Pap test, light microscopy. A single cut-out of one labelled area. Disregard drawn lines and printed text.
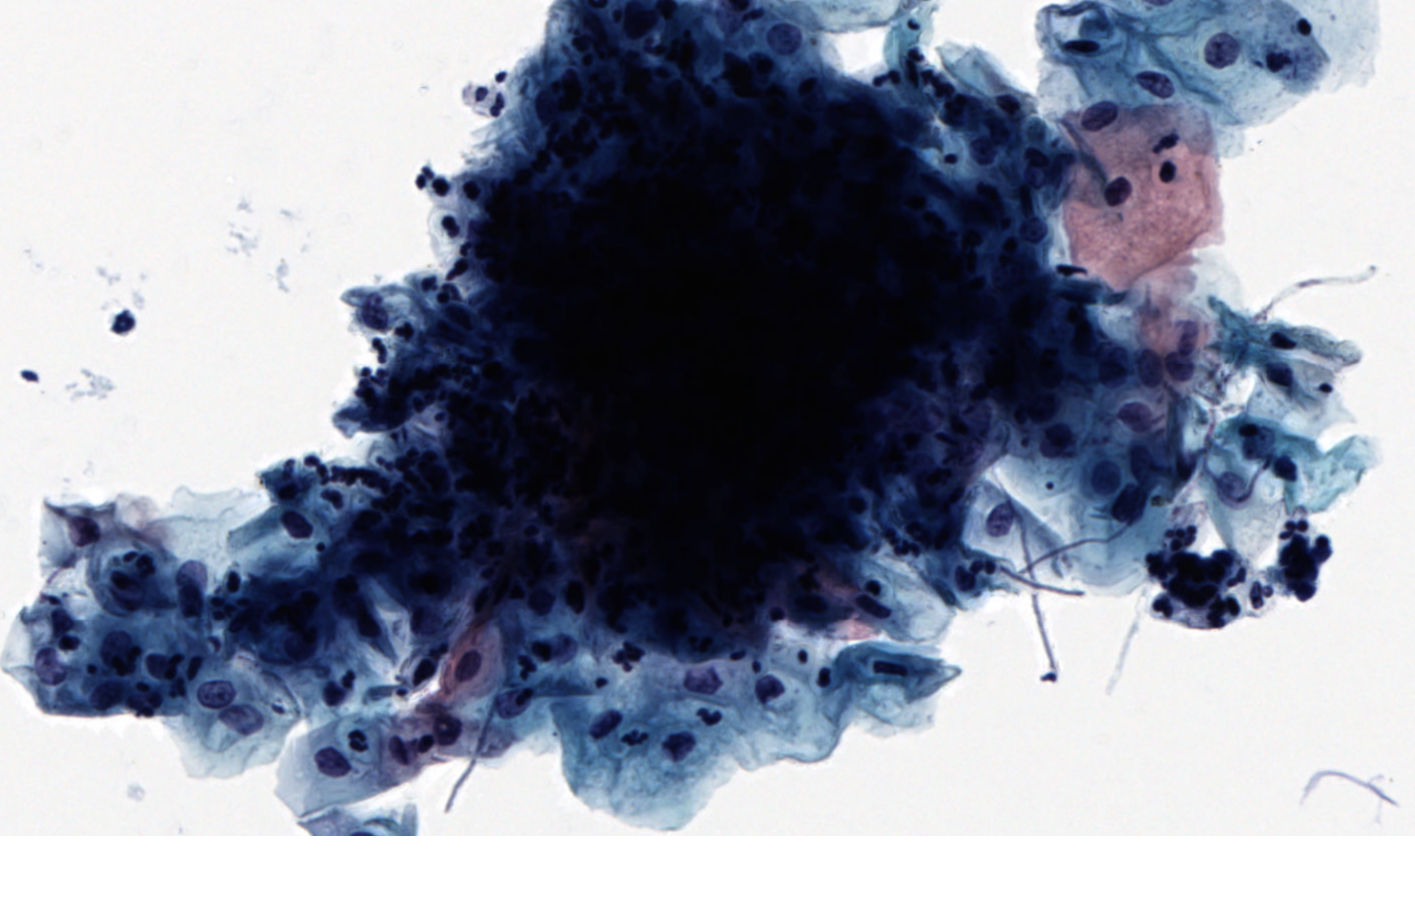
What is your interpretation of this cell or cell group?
Interpretation: Candida spp.